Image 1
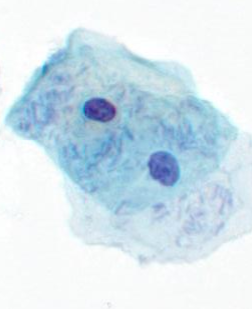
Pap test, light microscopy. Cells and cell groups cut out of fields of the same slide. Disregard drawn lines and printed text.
This shows Gardnerella vaginalis.
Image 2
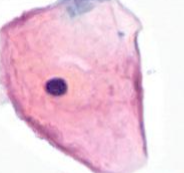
Read as superficial squamous cell(s).
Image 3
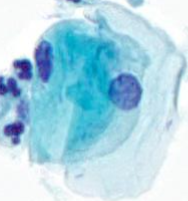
This shows intermediate squamous cell(s).
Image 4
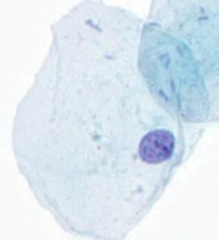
Read as intermediate squamous cell(s).
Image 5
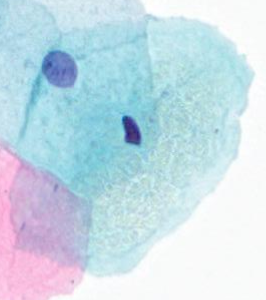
Read as superficial squamous cell(s).
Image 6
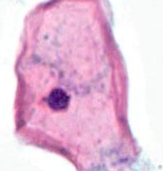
Interpretation: superficial squamous cell(s).
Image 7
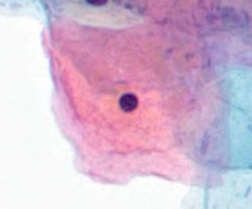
The finding here is superficial squamous cell(s).
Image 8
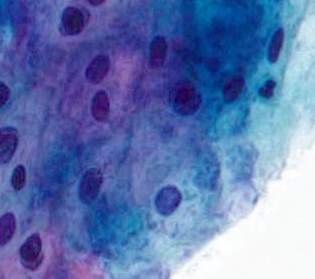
Gardnerella vaginalis. Category: organism.